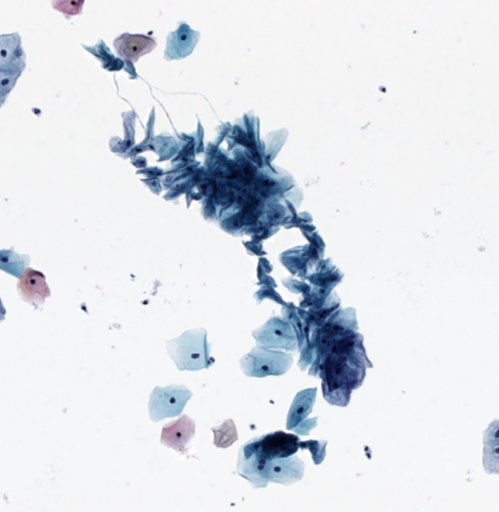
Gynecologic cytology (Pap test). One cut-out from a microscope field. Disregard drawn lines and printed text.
Seen here: Candida spp. (category: organism).